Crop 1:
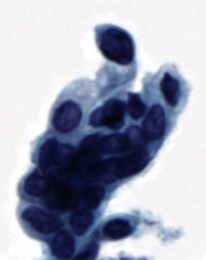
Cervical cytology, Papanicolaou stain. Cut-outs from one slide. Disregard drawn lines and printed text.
Finding: high-grade squamous intraepithelial lesion (HSIL)
Category: epithelial cell abnormality, squamous
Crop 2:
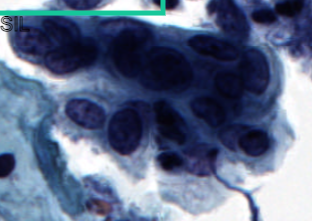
Finding: high-grade squamous intraepithelial lesion (HSIL)
Category: epithelial cell abnormality, squamous
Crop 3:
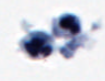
Finding: neutrophil(s)
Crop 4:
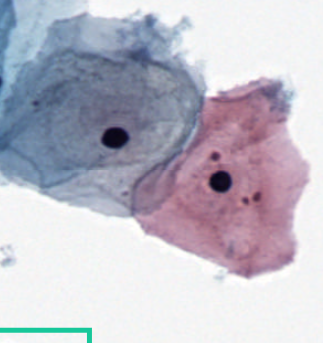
Finding: superficial squamous cell(s)
Category: normal cellular component
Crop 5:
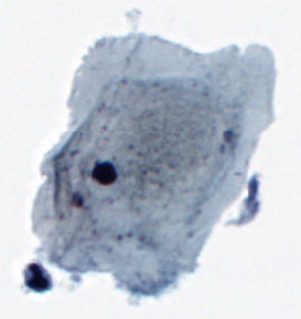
Finding: superficial squamous cell(s)
Category: normal cellular component